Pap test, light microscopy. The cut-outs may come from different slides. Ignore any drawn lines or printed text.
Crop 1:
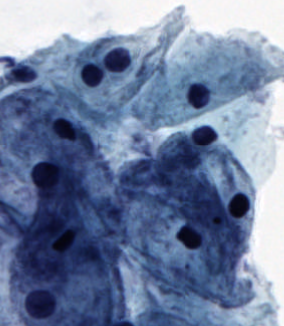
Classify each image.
This shows intermediate squamous cell(s).
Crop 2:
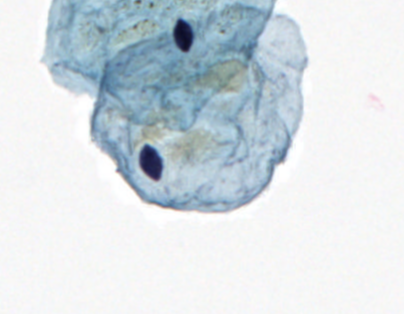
Read as intermediate squamous cell(s).
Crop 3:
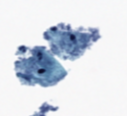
Gardnerella vaginalis. Category: organism.
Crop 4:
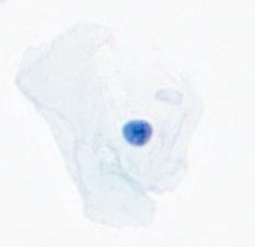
Intermediate squamous cell(s).
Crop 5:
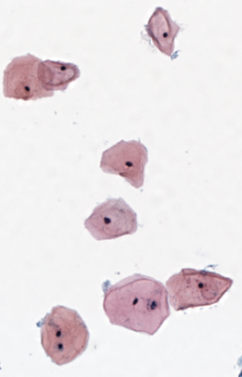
Superficial squamous cell(s).